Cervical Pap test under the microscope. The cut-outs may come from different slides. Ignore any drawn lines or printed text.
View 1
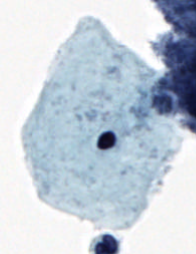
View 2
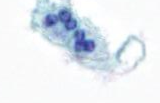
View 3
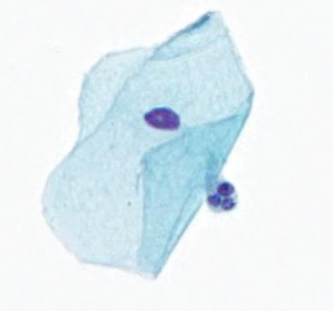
{"view_1": "intermediate squamous cell(s)", "view_2": "neutrophil(s)", "view_3": "intermediate squamous cell(s)"}